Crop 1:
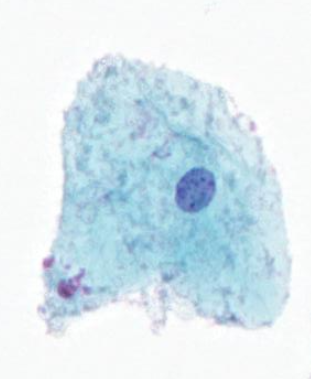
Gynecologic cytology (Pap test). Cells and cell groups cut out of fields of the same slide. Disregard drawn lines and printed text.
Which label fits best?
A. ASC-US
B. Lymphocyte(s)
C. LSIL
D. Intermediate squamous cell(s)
D. Intermediate squamous cell(s)
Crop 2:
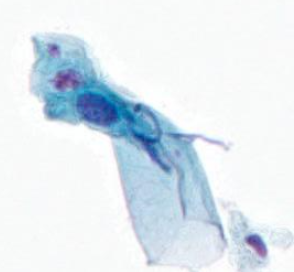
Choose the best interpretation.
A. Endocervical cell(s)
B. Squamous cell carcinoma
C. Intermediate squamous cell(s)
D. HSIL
C. Intermediate squamous cell(s)